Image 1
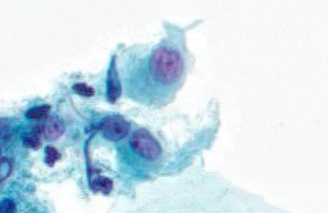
Cervical cytology, Papanicolaou stain.
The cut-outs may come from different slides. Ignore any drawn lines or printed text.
Read as squamous metaplasia.
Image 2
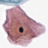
Interpretation: superficial squamous cell(s).
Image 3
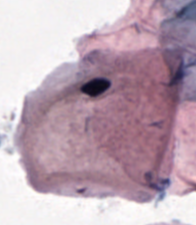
Interpretation: superficial squamous cell(s).
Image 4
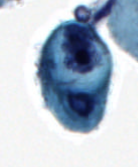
Seen here: high-grade squamous intraepithelial lesion (HSIL) (category: epithelial cell abnormality, squamous).
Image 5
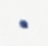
Interpretation: Trichomonas vaginalis.
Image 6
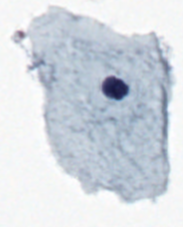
This shows superficial squamous cell(s).
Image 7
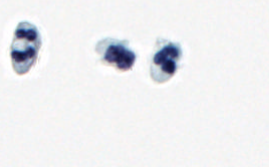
Polymorphonuclear neutrophil(s).
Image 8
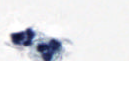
Interpretation: polymorphonuclear neutrophil(s).